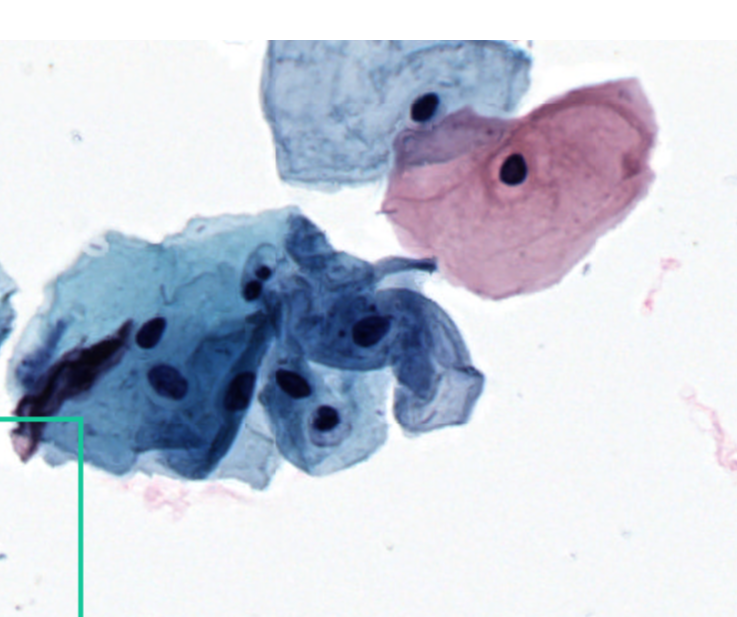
Cervical Pap test under the microscope.
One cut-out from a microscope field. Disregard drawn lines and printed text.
This shows superficial squamous cell(s).